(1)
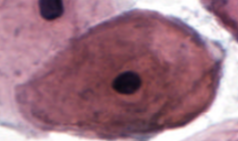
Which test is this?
Cervical Pap test under the microscope.
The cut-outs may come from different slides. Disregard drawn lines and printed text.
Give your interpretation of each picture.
Seen here: superficial squamous cell(s) (category: normal cellular component).
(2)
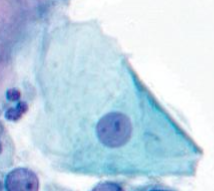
The finding here is intermediate squamous cell(s).